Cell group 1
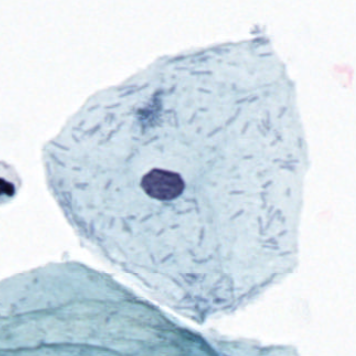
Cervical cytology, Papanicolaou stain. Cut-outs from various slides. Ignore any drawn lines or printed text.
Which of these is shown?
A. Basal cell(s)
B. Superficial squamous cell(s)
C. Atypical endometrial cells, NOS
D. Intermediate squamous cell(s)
D. Intermediate squamous cell(s)
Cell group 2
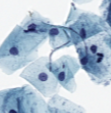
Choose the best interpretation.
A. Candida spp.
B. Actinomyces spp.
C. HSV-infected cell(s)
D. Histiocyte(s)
A. Candida spp.
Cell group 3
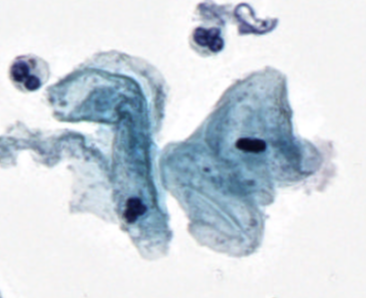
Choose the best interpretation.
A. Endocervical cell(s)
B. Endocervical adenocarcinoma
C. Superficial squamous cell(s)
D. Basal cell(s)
C. Superficial squamous cell(s)